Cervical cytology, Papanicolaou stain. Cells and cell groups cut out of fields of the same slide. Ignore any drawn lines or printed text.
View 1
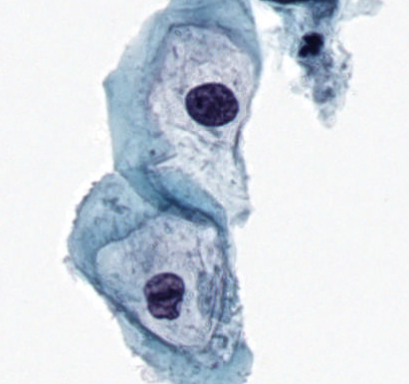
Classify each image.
Interpretation: LSIL.
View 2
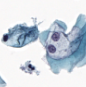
The finding here is LSIL.